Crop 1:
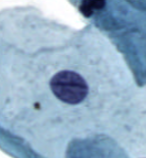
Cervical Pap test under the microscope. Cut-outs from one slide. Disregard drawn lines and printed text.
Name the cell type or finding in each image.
This shows intermediate squamous cell(s).
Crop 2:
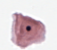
Superficial squamous cell(s). Category: normal cellular component.
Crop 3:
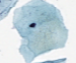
Seen here: superficial squamous cell(s) (category: normal cellular component).
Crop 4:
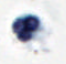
Interpretation: neutrophil(s).
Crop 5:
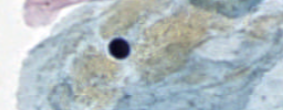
The finding here is superficial squamous cell(s).